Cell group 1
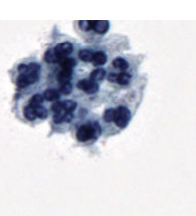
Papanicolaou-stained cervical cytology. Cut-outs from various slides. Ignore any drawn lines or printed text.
The finding here is polymorphonuclear neutrophil(s).
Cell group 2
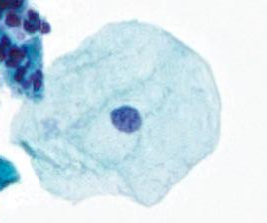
Intermediate squamous cell(s).
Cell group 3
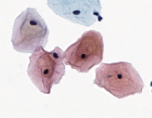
This shows superficial squamous cell(s).
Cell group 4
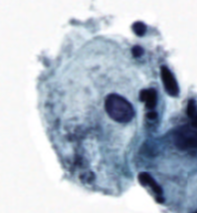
The finding here is shift in flora suggestive of bacterial vaginosis.
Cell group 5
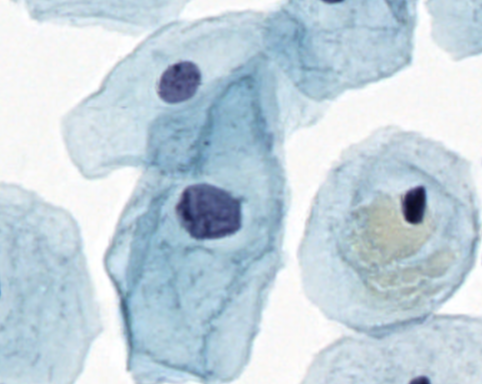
Atypical squamous cells of undetermined significance (ASC-US).
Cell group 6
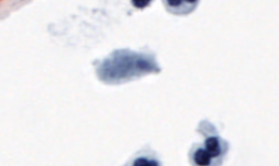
Interpretation: Trichomonas vaginalis.